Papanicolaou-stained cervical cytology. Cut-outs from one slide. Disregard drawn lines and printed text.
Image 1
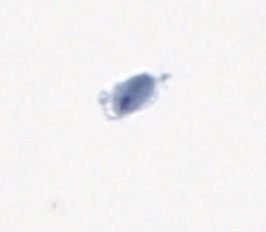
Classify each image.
The finding here is Trichomonas vaginalis.
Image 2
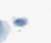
This shows Trichomonas vaginalis.
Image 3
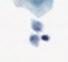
Seen here: Trichomonas vaginalis (category: organism).
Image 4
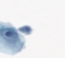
Seen here: Trichomonas vaginalis (category: organism).
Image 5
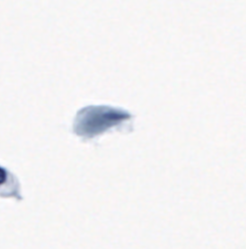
Trichomonas vaginalis. Category: organism.
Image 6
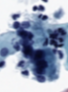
Endocervical glandular cell(s).
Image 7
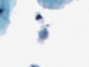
Interpretation: Trichomonas vaginalis.
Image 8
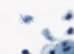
Trichomonas vaginalis.